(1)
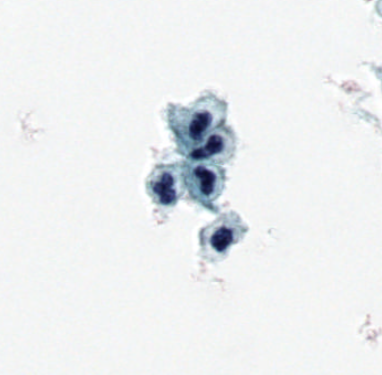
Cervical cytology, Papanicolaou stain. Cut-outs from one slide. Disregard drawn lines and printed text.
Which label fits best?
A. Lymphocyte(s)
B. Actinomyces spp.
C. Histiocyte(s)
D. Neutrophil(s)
D. Neutrophil(s)
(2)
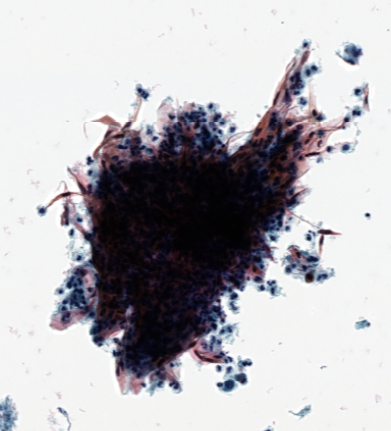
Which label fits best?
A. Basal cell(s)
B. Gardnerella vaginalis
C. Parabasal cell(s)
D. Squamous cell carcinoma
D. Squamous cell carcinoma
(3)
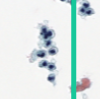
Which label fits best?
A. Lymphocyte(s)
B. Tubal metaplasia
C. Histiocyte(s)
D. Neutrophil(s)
D. Neutrophil(s)